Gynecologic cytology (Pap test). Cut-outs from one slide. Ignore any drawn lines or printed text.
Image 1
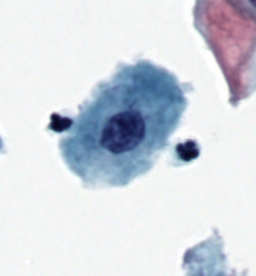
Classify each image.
Read as parabasal cell(s).
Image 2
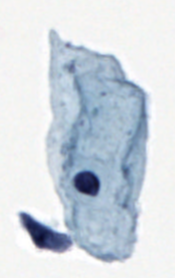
This shows intermediate squamous cell(s).
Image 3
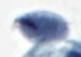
This shows Trichomonas vaginalis.
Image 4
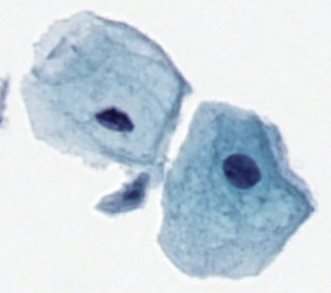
This shows intermediate squamous cell(s).
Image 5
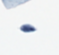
Trichomonas vaginalis. Category: organism.
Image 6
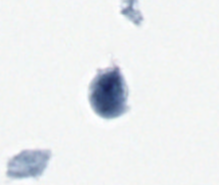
Trichomonas vaginalis. Category: organism.
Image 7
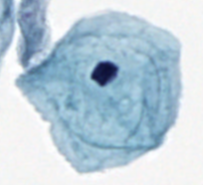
Seen here: intermediate squamous cell(s) (category: normal cellular component).
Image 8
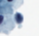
Trichomonas vaginalis. Category: organism.